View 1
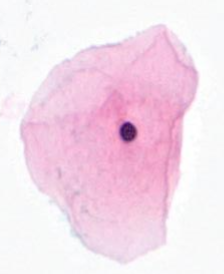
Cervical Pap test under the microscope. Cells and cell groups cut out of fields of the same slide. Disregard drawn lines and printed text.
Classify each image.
This shows superficial squamous cell(s).
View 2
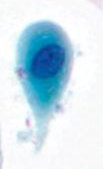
The finding here is squamous metaplasia.
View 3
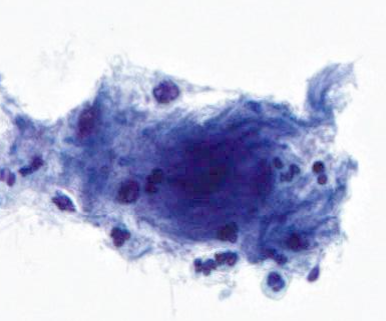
The finding here is bacteria morphologically consistent with Actinomyces spp.
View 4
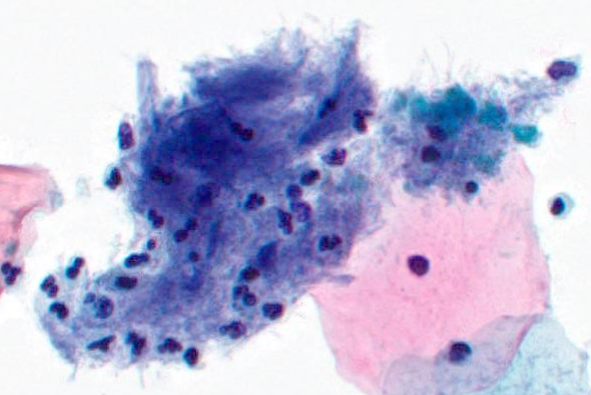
Bacteria morphologically consistent with Actinomyces spp. Category: organism.
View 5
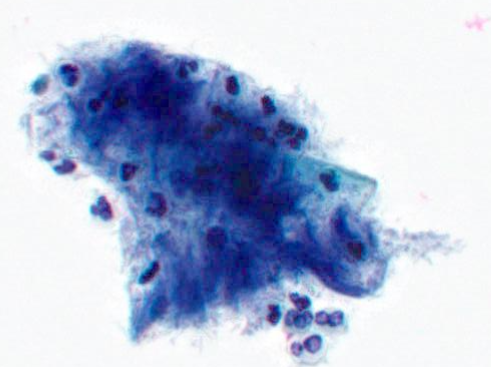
Bacteria morphologically consistent with Actinomyces spp. Category: organism.